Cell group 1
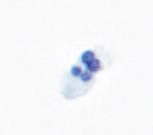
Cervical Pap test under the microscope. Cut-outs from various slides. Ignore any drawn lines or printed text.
The finding here is polymorphonuclear neutrophil(s).
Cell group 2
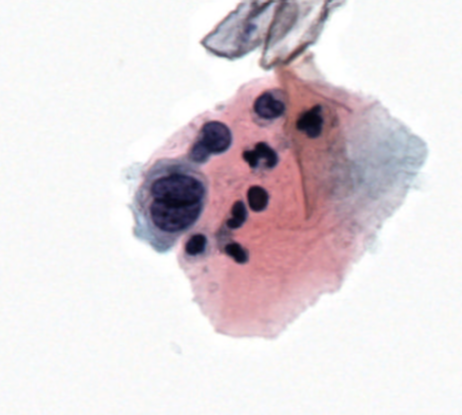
Interpretation: high-grade squamous intraepithelial lesion (HSIL).
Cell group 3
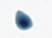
This shows basal cell(s).